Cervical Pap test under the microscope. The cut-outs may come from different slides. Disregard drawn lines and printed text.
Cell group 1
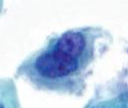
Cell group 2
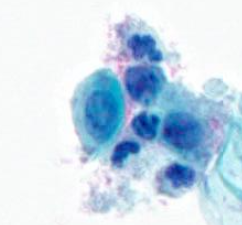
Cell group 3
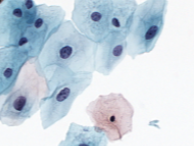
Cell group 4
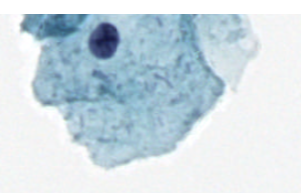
Cell group 1: squamous metaplasia
Cell group 2: squamous metaplasia
Cell group 3: atypical squamous cells of undetermined significance (ASC-US)
Cell group 4: intermediate squamous cell(s)